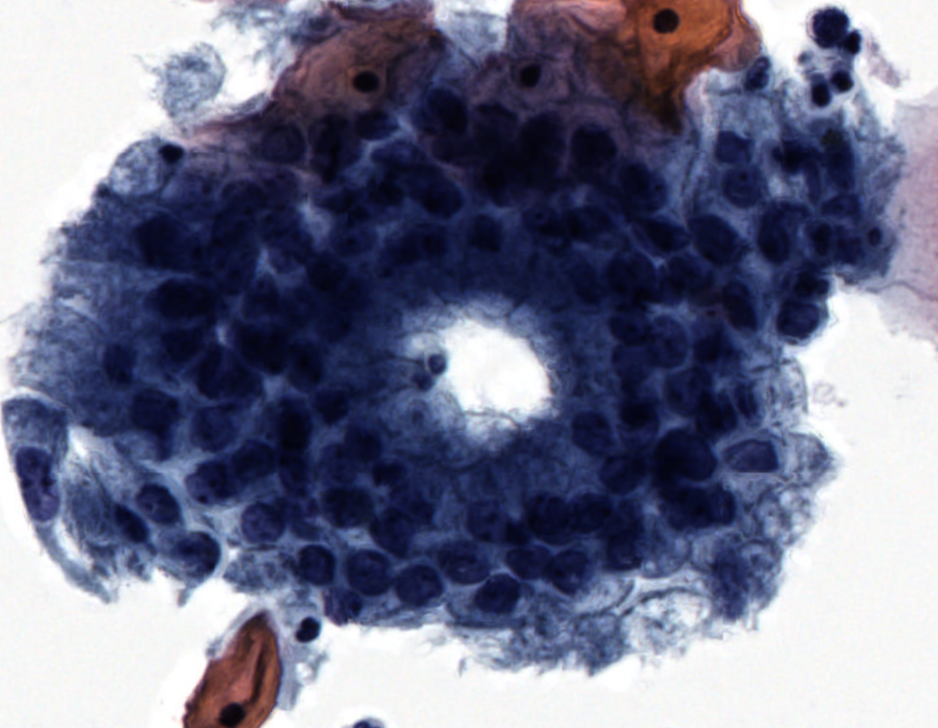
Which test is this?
Pap test, light microscopy.
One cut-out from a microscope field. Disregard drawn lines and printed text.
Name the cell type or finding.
Endocervical cell(s).